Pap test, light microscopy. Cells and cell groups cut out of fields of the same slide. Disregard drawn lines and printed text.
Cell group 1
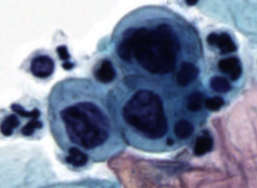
The finding here is HSIL.
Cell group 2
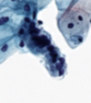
Endocervical cell(s).
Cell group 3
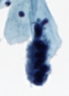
Interpretation: endocervical cell(s).